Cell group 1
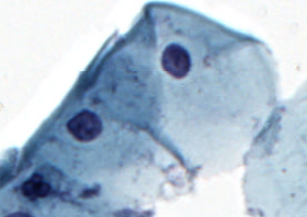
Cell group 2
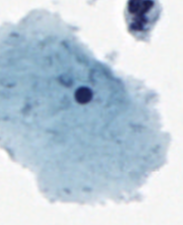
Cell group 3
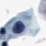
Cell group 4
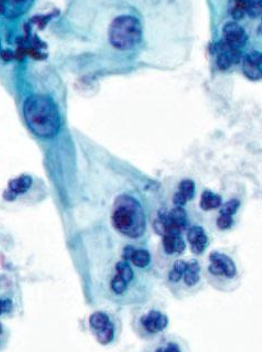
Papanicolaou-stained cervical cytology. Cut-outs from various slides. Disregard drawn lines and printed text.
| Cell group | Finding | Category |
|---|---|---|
| 1 | intermediate squamous cell(s) | normal cellular component |
| 2 | superficial squamous cell(s) | normal cellular component |
| 3 | squamous cell(s) with repair | non-neoplastic finding |
| 4 | intermediate squamous cell(s) | normal cellular component |